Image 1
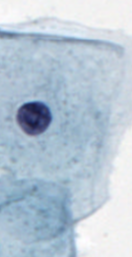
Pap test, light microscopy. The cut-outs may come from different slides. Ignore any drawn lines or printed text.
Read as intermediate squamous cell(s).
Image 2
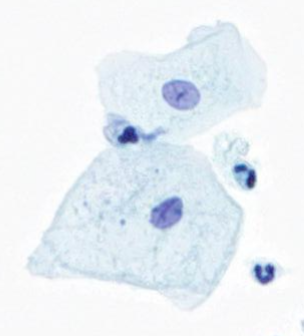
The finding here is intermediate squamous cell(s).
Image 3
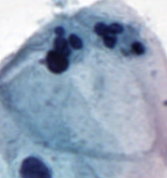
Superficial squamous cell(s). Category: normal cellular component.
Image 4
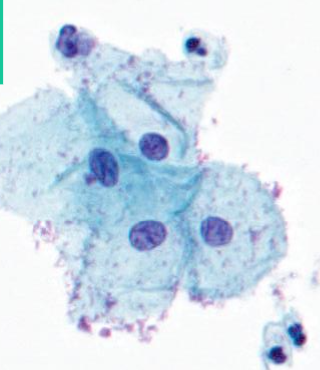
The finding here is intermediate squamous cell(s).